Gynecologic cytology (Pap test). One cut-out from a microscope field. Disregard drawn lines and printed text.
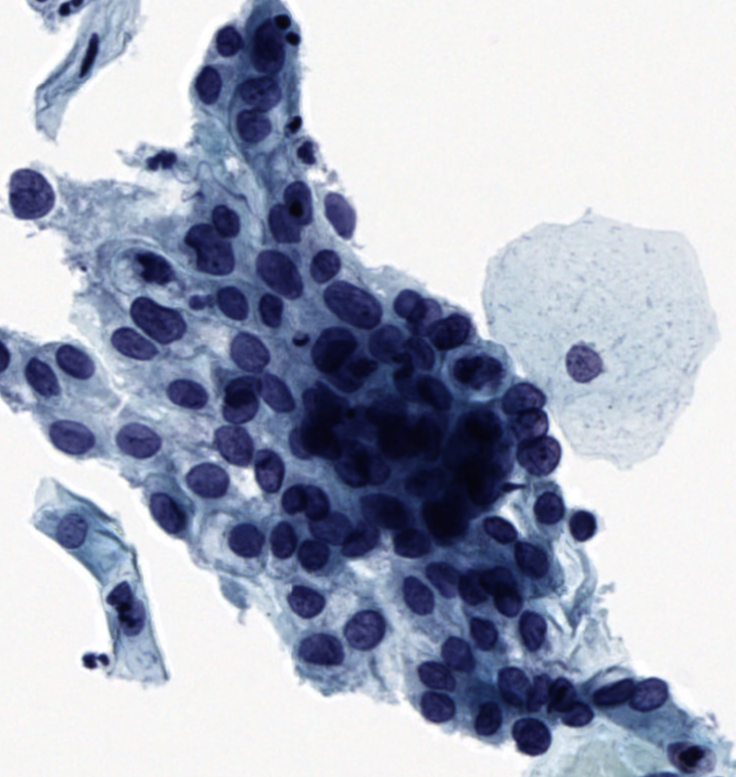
Read as atypical squamous cells, cannot exclude HSIL (ASC-H).